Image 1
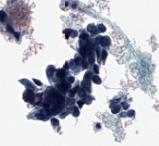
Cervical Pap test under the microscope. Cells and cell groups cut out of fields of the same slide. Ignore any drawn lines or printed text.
{"finding": "HSIL", "category": "epithelial cell abnormality, squamous"}
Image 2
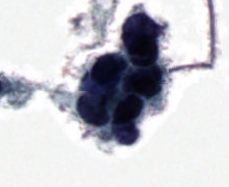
{"finding": "HSIL", "category": "epithelial cell abnormality, squamous"}
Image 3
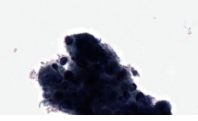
{"finding": "HSIL", "category": "epithelial cell abnormality, squamous"}
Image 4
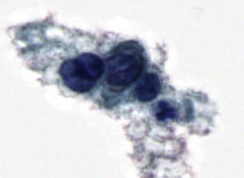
{"finding": "HSIL", "category": "epithelial cell abnormality, squamous"}
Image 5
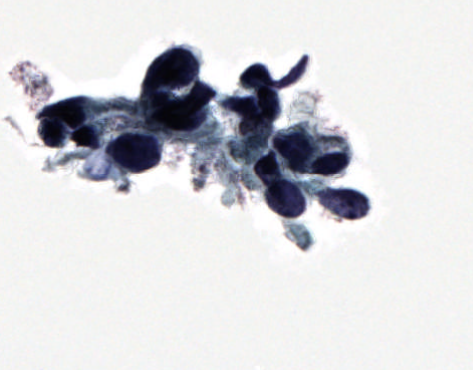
{"finding": "HSIL", "category": "epithelial cell abnormality, squamous"}
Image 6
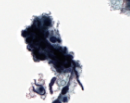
{"finding": "HSIL", "category": "epithelial cell abnormality, squamous"}
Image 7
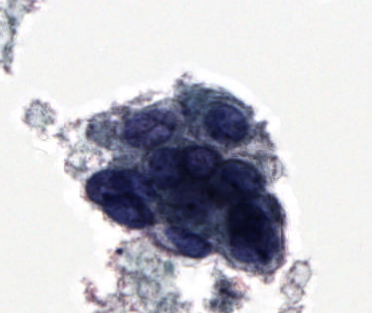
{"finding": "HSIL", "category": "epithelial cell abnormality, squamous"}
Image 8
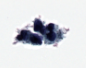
{"finding": "HSIL", "category": "epithelial cell abnormality, squamous"}